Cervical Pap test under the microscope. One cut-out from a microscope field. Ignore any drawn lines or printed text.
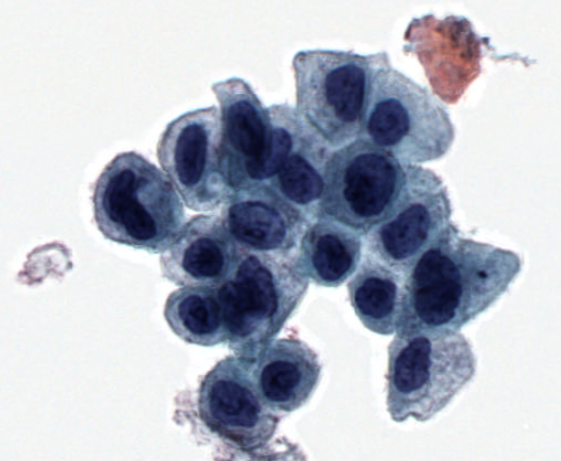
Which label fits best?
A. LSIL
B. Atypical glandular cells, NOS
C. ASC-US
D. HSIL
D. HSIL